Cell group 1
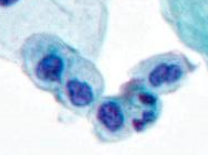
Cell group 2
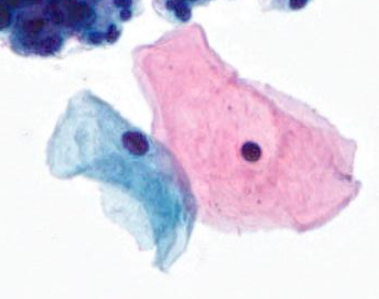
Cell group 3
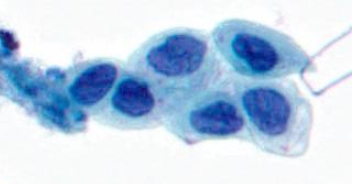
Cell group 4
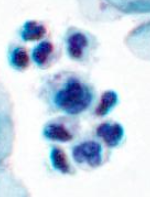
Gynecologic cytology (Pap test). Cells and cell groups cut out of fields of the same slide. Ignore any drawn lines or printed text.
Cell group 1: high-grade squamous intraepithelial lesion (HSIL)
Cell group 2: superficial squamous cell(s)
Cell group 3: ASC-H
Cell group 4: polymorphonuclear neutrophil(s)